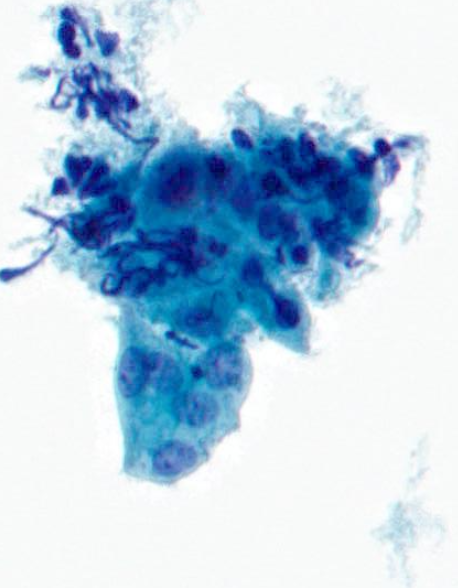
Cervical cytology, Papanicolaou stain.
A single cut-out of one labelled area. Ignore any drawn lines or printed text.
Seen here: squamous cell(s) with repair (category: non-neoplastic finding).